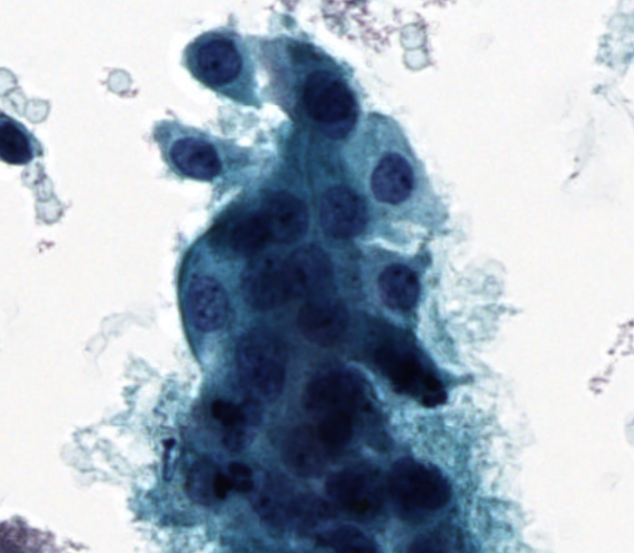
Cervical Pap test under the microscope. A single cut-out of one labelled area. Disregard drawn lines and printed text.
Read as squamous metaplasia.